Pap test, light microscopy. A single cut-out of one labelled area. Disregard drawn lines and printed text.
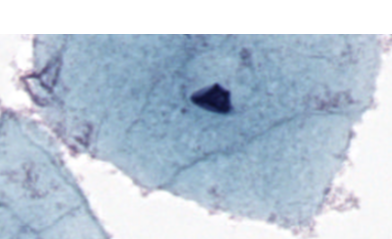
This shows intermediate squamous cell(s).